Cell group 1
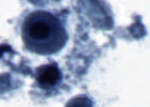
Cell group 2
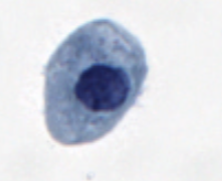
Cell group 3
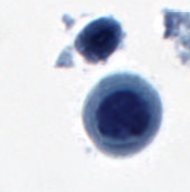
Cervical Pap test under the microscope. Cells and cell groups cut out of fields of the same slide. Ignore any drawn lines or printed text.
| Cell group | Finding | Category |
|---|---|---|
| 1 | basal cell(s) | normal cellular component |
| 2 | parabasal cell(s) | normal cellular component |
| 3 | ASC-H | epithelial cell abnormality, squamous |